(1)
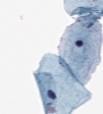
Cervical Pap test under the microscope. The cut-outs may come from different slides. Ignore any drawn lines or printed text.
{"finding": "intermediate squamous cell(s)", "category": "normal cellular component"}
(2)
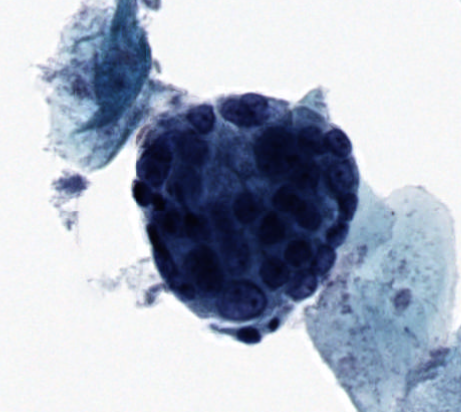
{"finding": "endometrial cells"}
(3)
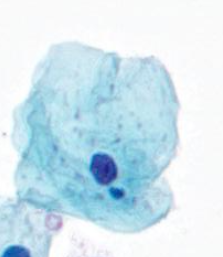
{"finding": "intermediate squamous cell(s)", "category": "normal cellular component"}
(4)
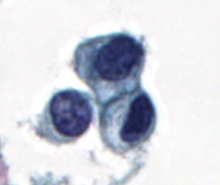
{"finding": "endocervical cell(s)", "category": "normal cellular component"}
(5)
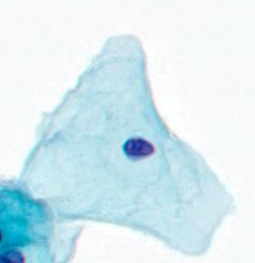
{"finding": "superficial squamous cell(s)", "category": "normal cellular component"}